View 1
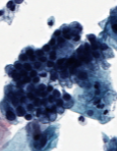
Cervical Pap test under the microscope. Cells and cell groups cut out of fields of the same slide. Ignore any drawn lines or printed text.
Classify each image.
Endocervical cell(s). Category: normal cellular component.
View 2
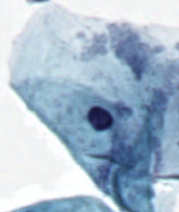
Interpretation: superficial squamous cell(s).
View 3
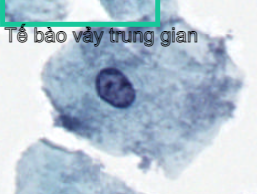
The finding here is intermediate squamous cell(s).
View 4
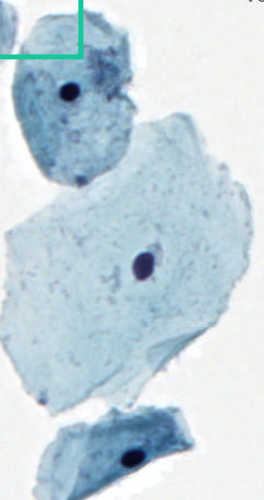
Superficial squamous cell(s). Category: normal cellular component.
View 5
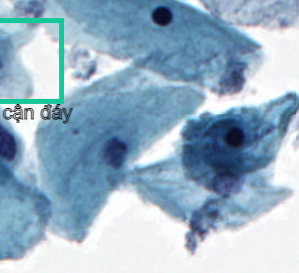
Seen here: superficial squamous cell(s) (category: normal cellular component).
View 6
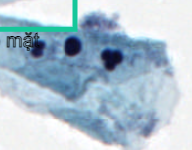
Superficial squamous cell(s). Category: normal cellular component.
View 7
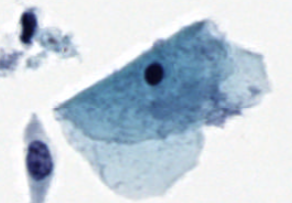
Read as intermediate squamous cell(s).
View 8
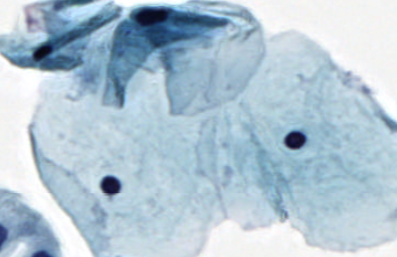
This shows superficial squamous cell(s).